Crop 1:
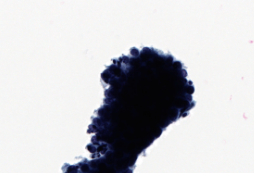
Cervical Pap test under the microscope.
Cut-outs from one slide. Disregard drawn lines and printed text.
Read as atypical squamous cells, cannot exclude HSIL (ASC-H).
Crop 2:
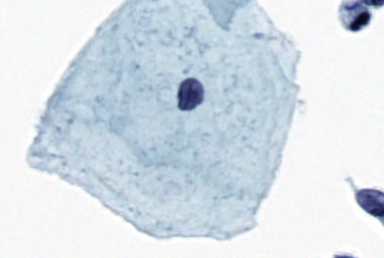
Intermediate squamous cell(s). Category: normal cellular component.